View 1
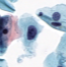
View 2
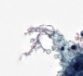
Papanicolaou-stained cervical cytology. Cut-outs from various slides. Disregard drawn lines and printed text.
View 1: ASC-US
View 2: Candida spp.